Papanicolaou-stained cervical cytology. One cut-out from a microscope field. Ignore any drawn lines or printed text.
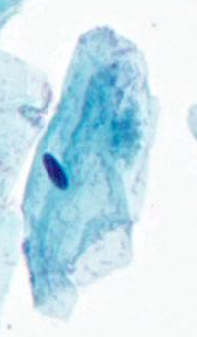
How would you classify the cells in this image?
Seen here: superficial squamous cell(s) (category: normal cellular component).